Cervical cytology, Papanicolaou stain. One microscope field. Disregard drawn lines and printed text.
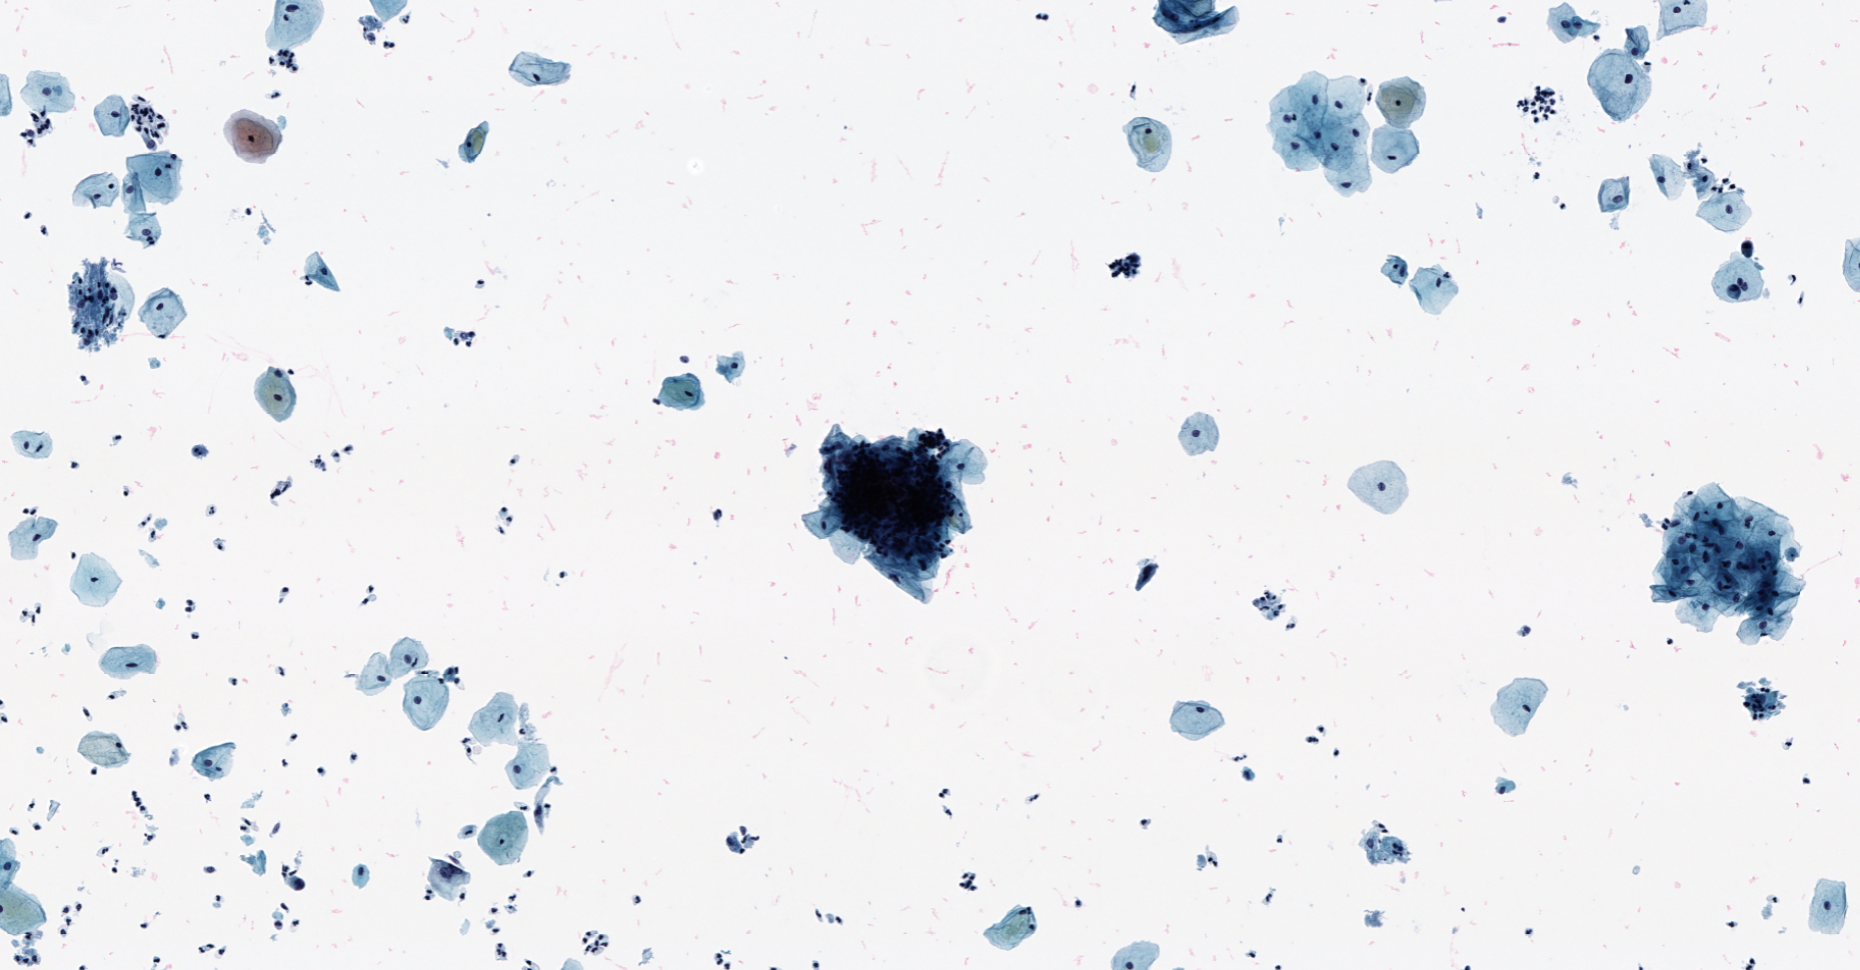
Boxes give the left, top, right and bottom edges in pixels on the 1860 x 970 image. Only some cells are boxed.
1. ASC-H: left=767, top=392, right=1018, bottom=611